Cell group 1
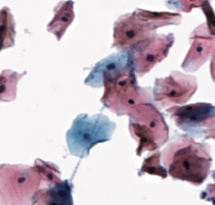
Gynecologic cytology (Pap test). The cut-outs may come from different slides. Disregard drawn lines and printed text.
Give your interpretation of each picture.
Candida spp.
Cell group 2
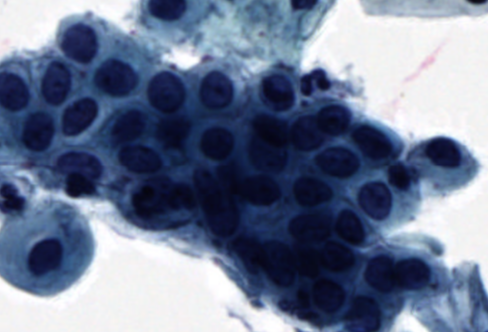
The finding here is endocervical cell(s).
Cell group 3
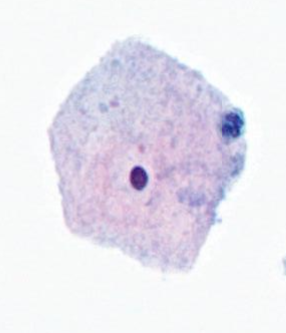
Interpretation: superficial squamous cell(s).
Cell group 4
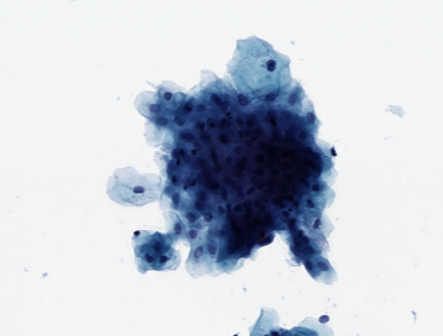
This shows intermediate squamous cell(s).
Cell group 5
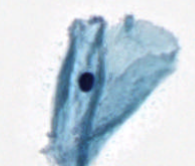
Interpretation: superficial squamous cell(s).
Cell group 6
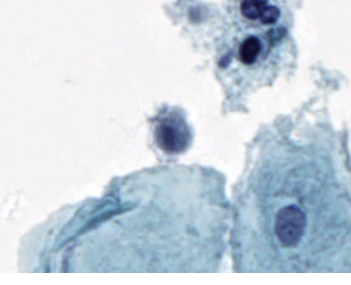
Interpretation: Trichomonas vaginalis.
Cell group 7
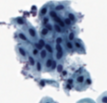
The finding here is ASC-H.
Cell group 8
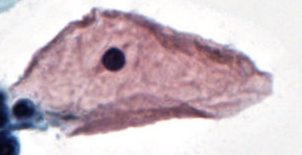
Read as superficial squamous cell(s).